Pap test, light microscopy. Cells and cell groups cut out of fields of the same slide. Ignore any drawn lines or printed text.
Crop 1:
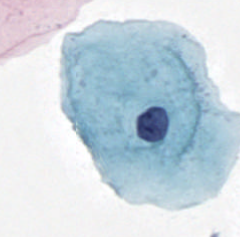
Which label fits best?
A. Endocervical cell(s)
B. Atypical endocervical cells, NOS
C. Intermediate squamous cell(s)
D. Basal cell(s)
C. Intermediate squamous cell(s)
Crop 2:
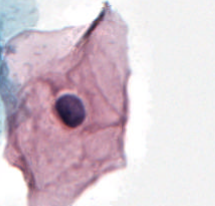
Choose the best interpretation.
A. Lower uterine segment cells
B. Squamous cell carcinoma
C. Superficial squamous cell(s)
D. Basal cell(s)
C. Superficial squamous cell(s)
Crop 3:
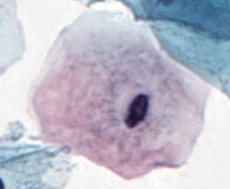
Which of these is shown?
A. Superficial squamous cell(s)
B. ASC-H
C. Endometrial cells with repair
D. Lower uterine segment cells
A. Superficial squamous cell(s)